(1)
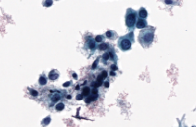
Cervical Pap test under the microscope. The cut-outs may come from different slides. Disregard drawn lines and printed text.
Interpretation: HSIL.
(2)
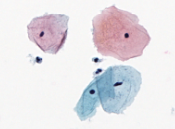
This shows superficial squamous cell(s).
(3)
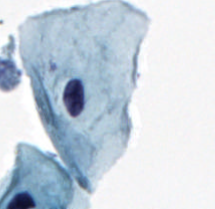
Superficial squamous cell(s).
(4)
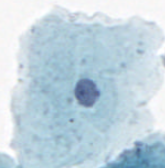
Seen here: superficial squamous cell(s) (category: normal cellular component).
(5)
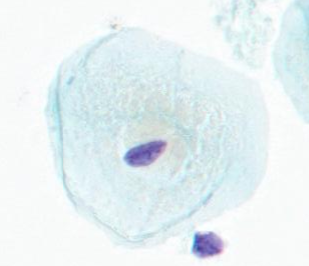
Superficial squamous cell(s).
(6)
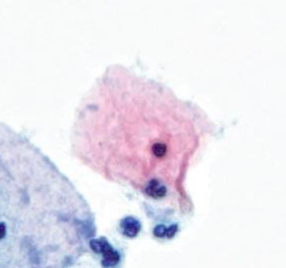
Seen here: superficial squamous cell(s) (category: normal cellular component).
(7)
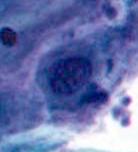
Read as cellular changes consistent with herpes simplex virus.
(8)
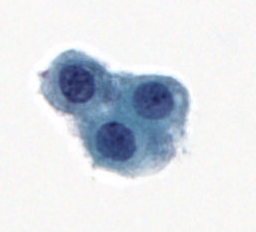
Interpretation: squamous metaplasia.